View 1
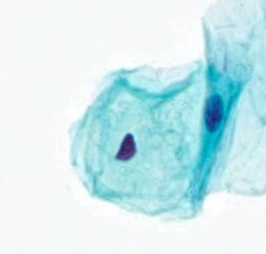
Cervical Pap test under the microscope.
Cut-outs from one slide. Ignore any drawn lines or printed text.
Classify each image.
ASC-US.
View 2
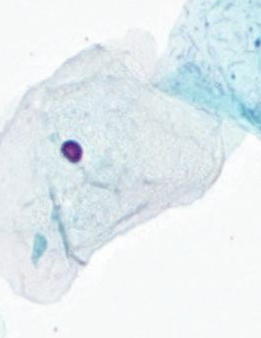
Seen here: superficial squamous cell(s) (category: normal cellular component).
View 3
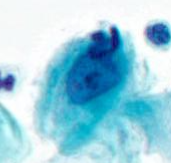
This shows low-grade squamous intraepithelial lesion (LSIL).
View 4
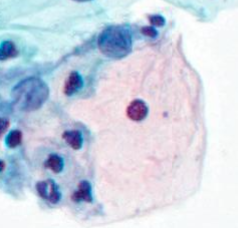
Read as superficial squamous cell(s).
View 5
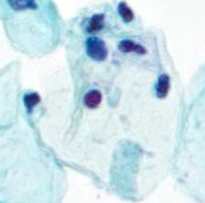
Seen here: superficial squamous cell(s) (category: normal cellular component).
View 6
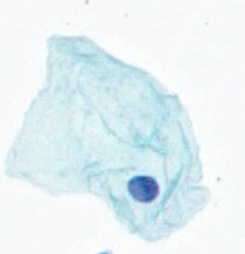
ASC-US.